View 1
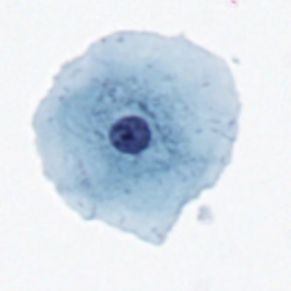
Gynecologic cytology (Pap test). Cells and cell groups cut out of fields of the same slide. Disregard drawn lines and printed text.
Finding: intermediate squamous cell(s)
Category: normal cellular component
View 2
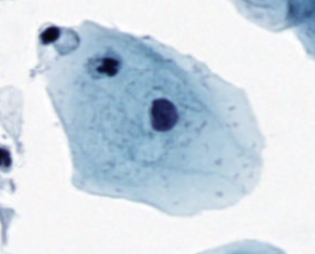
Finding: superficial squamous cell(s)
Category: normal cellular component
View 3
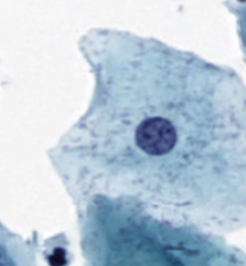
Finding: intermediate squamous cell(s)
Category: normal cellular component
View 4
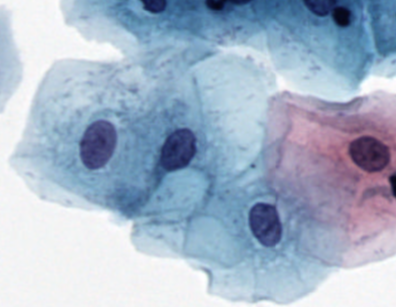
Finding: intermediate squamous cell(s)
Category: normal cellular component